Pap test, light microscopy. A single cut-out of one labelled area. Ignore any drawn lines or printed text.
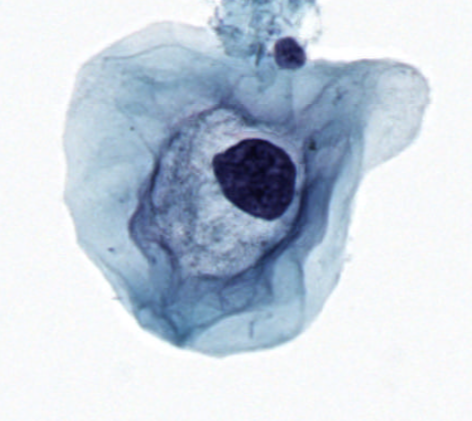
Low-grade squamous intraepithelial lesion (LSIL).